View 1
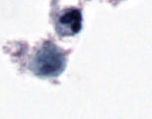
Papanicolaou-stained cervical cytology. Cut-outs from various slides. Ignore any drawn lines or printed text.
Trichomonas vaginalis. Category: organism.
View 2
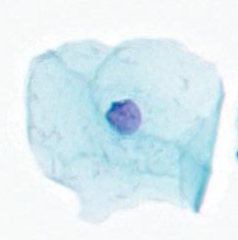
Interpretation: intermediate squamous cell(s).
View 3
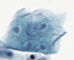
Interpretation: squamous cell(s) with a perinuclear halo.
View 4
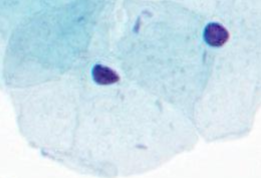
The finding here is superficial squamous cell(s).
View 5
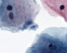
Trichomonas vaginalis. Category: organism.
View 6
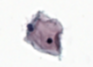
Superficial squamous cell(s).